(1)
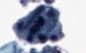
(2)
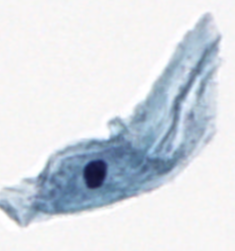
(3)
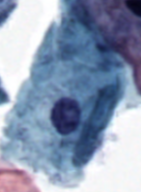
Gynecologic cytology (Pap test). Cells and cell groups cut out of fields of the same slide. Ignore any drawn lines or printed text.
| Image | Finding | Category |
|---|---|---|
| 1 | endocervical glandular cell(s) | normal cellular component |
| 2 | intermediate squamous cell(s) | normal cellular component |
| 3 | intermediate squamous cell(s) | normal cellular component |